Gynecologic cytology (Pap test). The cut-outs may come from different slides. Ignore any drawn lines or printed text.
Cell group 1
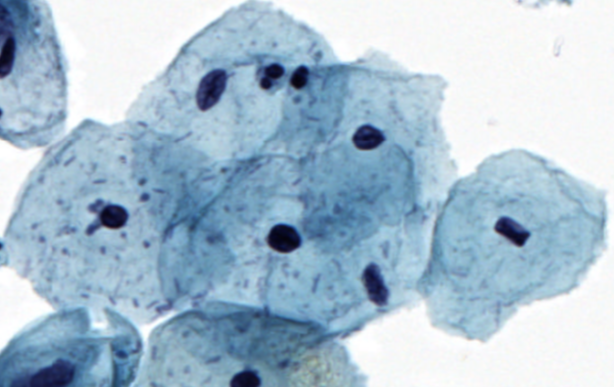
Superficial squamous cell(s). Category: normal cellular component.
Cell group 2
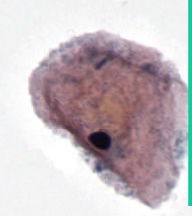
Interpretation: superficial squamous cell(s).
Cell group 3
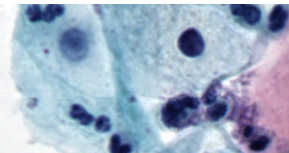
Intermediate squamous cell(s).